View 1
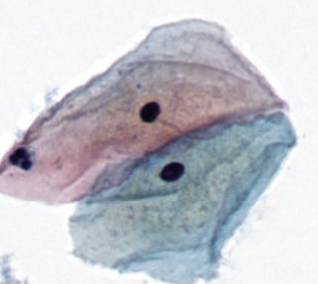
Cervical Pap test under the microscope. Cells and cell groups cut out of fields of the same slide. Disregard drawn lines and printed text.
Finding: superficial squamous cell(s)
Category: normal cellular component
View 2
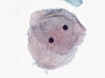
Finding: superficial squamous cell(s)
Category: normal cellular component
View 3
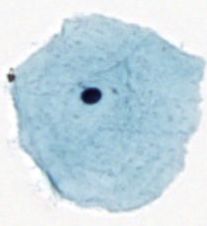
Finding: superficial squamous cell(s)
Category: normal cellular component
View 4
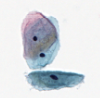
Finding: superficial squamous cell(s)
Category: normal cellular component
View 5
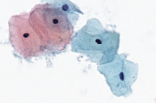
Finding: superficial squamous cell(s)
Category: normal cellular component